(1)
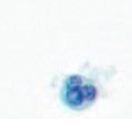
Gynecologic cytology (Pap test).
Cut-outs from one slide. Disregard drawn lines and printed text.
Finding: neutrophil(s)
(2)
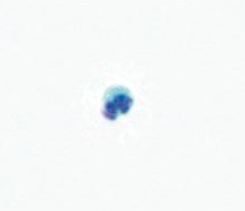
Finding: neutrophil(s)
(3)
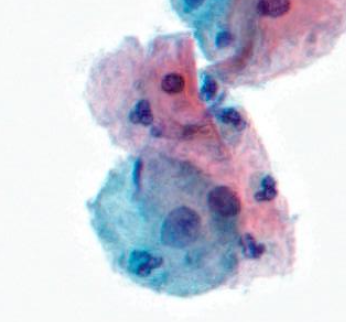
Finding: ASC-US
Category: epithelial cell abnormality, squamous